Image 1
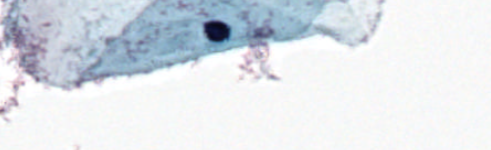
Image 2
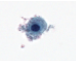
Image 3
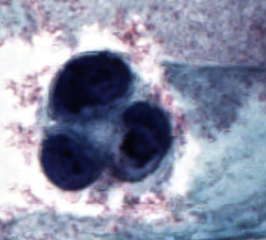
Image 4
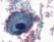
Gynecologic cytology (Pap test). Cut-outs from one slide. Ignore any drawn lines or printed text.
Image 1: superficial squamous cell(s)
Image 2: squamous metaplasia
Image 3: endocervical adenocarcinoma
Image 4: parabasal cell(s)